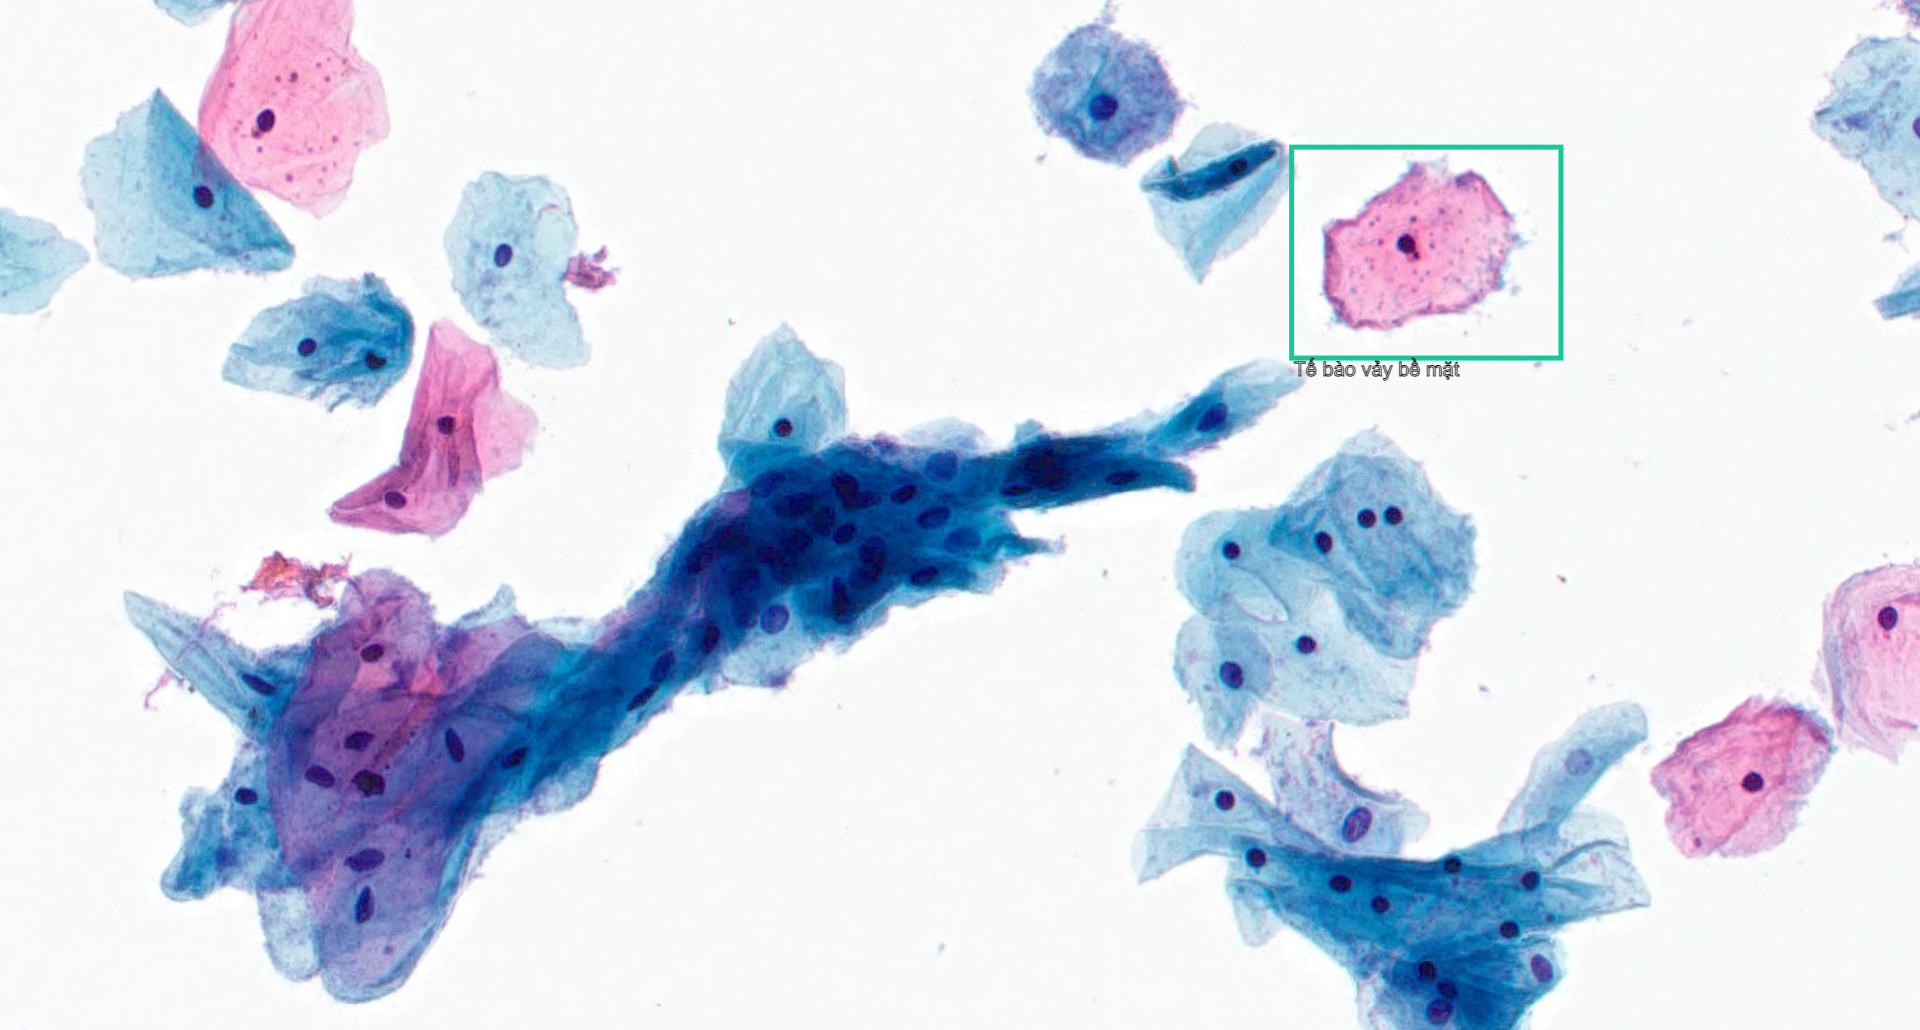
Papanicolaou-stained cervical cytology.
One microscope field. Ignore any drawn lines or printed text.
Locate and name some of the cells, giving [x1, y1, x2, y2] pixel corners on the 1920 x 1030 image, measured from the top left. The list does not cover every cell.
- [414, 146, 657, 392]: superficial squamous cell(s)
- [896, 347, 1309, 548]: squamous metaplasia
- [1022, 0, 1202, 197]: shift in flora suggestive of bacterial vaginosis
- [1292, 147, 1561, 358]: superficial squamous cell(s)
- [1647, 681, 1866, 876]: superficial squamous cell(s)